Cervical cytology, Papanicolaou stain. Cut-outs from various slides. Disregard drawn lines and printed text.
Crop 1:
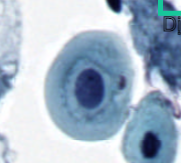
Squamous metaplasia.
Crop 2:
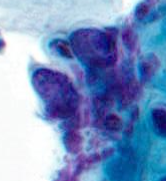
This shows high-grade squamous intraepithelial lesion (HSIL).
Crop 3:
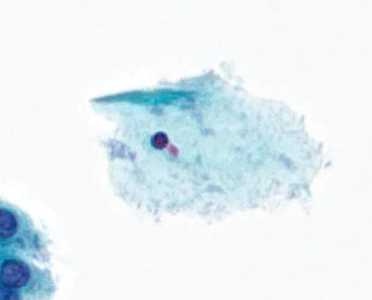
Interpretation: superficial squamous cell(s).
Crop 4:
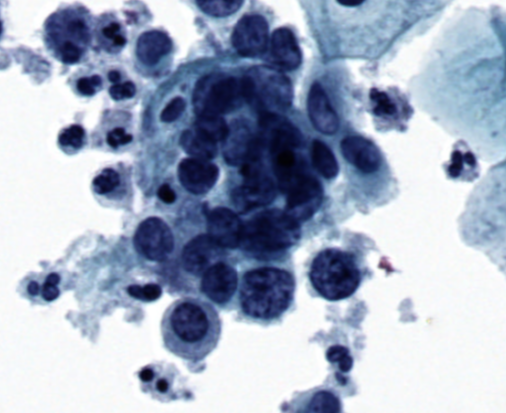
Interpretation: atypical squamous cells, cannot exclude HSIL (ASC-H).